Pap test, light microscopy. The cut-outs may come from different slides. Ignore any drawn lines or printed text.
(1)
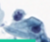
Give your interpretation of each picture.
Read as low-grade squamous intraepithelial lesion (LSIL).
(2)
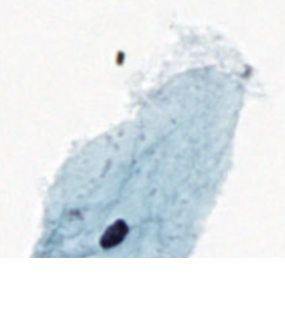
Interpretation: superficial squamous cell(s).